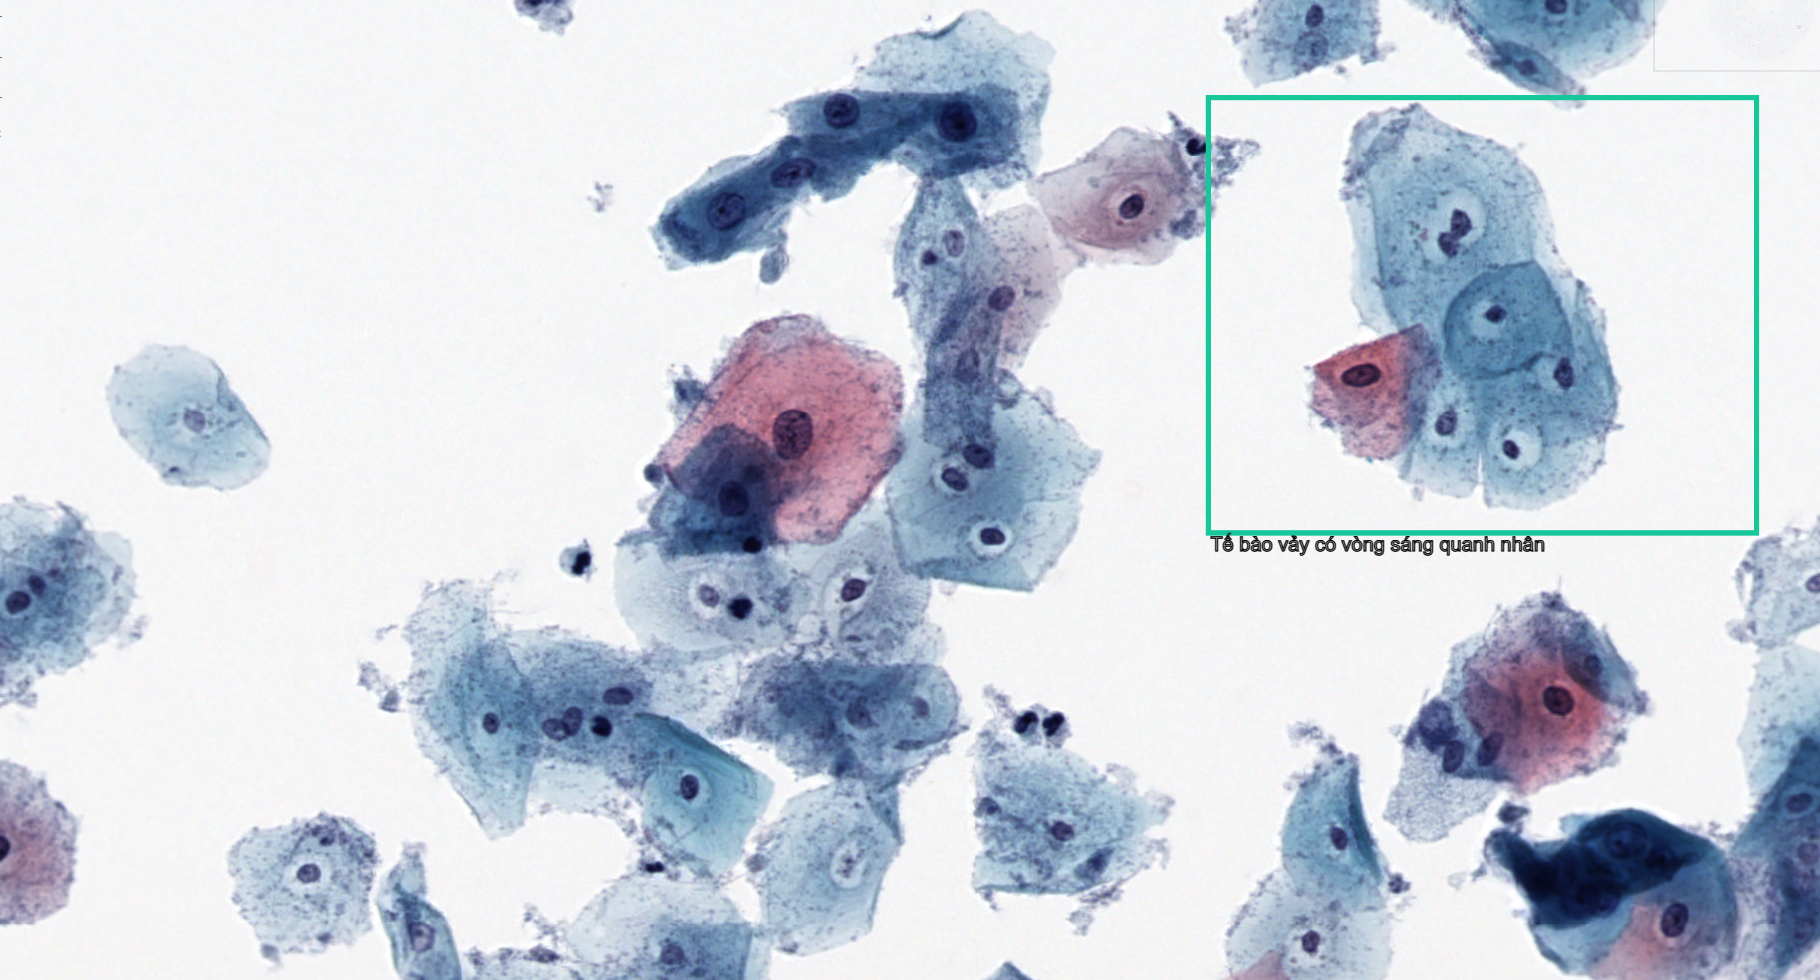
Cervical cytology, Papanicolaou stain.
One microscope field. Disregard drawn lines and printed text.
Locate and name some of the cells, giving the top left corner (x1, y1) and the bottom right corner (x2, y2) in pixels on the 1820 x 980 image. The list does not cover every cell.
Squamous cell(s) with a perinuclear halo at x1=155, y1=748, x2=459, y2=974
Squamous cell(s) with a perinuclear halo at x1=808, y1=366, x2=1169, y2=696
Superficial squamous cell(s) at x1=1208, y1=98, x2=1757, y2=533